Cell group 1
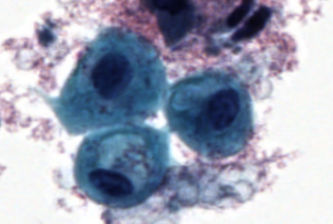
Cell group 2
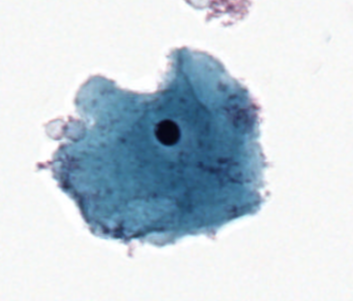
Cervical cytology, Papanicolaou stain.
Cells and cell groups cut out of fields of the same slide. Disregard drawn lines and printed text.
Cell group 1: parabasal cell(s)
Cell group 2: superficial squamous cell(s)